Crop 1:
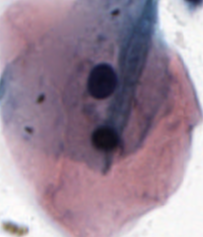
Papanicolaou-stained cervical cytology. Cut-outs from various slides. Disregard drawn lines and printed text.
Superficial squamous cell(s).
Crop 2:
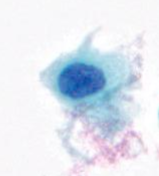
ASC-H.
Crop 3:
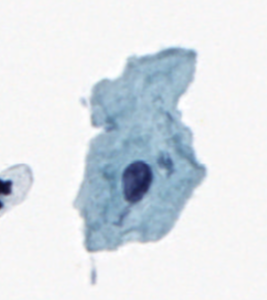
This shows intermediate squamous cell(s).
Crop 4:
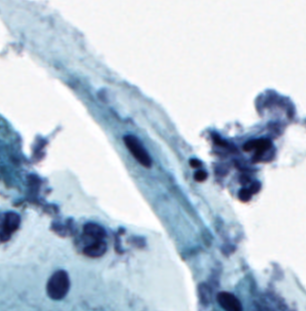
Read as superficial squamous cell(s).
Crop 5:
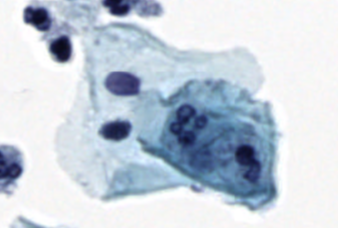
Intermediate squamous cell(s).
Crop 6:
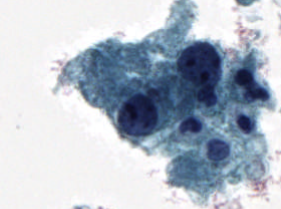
Seen here: HSIL (category: epithelial cell abnormality, squamous).
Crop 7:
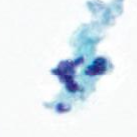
The finding here is neutrophil(s).
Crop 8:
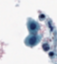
This shows parabasal cell(s).